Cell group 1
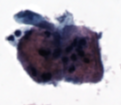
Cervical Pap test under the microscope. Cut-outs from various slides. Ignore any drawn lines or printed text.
Finding: shift in flora suggestive of bacterial vaginosis
Category: organism
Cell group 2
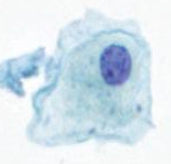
Finding: intermediate squamous cell(s)
Category: normal cellular component
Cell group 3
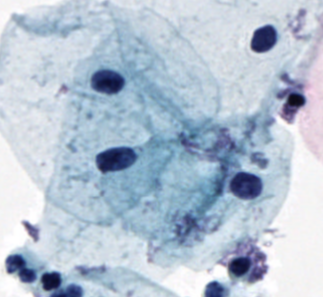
Finding: intermediate squamous cell(s)
Category: normal cellular component